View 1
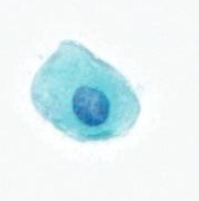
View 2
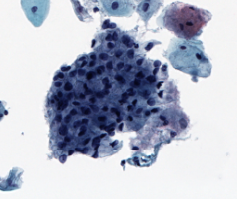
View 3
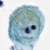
Gynecologic cytology (Pap test).
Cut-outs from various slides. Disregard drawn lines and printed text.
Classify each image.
View 1: squamous metaplasia
View 2: endocervical cell(s)
View 3: intermediate squamous cell(s)